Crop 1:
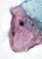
Papanicolaou-stained cervical cytology.
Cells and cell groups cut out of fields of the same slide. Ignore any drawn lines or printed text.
Read as superficial squamous cell(s).
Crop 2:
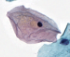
Superficial squamous cell(s).
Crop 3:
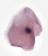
Read as superficial squamous cell(s).